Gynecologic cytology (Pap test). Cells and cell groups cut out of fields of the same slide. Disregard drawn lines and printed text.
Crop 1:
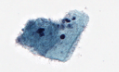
The finding here is superficial squamous cell(s).
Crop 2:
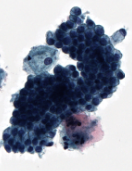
The finding here is endocervical glandular cell(s).
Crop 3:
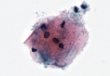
Interpretation: superficial squamous cell(s).
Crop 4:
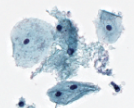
This shows superficial squamous cell(s).
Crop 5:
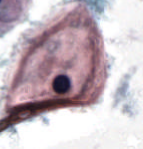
Superficial squamous cell(s).
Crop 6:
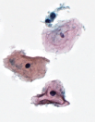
Superficial squamous cell(s). Category: normal cellular component.